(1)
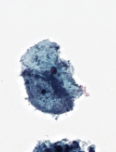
Cervical Pap test under the microscope.
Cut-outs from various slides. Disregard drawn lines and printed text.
{"finding": "Gardnerella vaginalis", "category": "organism"}
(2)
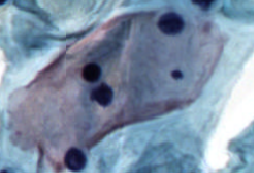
{"finding": "keratotic change", "category": "non-neoplastic finding"}
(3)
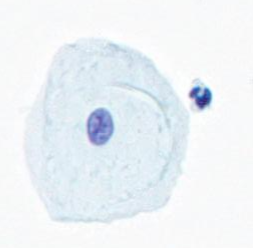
{"finding": "intermediate squamous cell(s)", "category": "normal cellular component"}
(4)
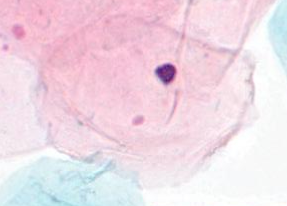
{"finding": "superficial squamous cell(s)", "category": "normal cellular component"}
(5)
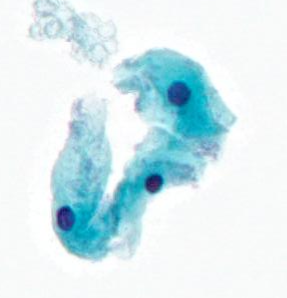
{"finding": "intermediate squamous cell(s)", "category": "normal cellular component"}
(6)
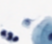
{"finding": "Trichomonas vaginalis", "category": "organism"}
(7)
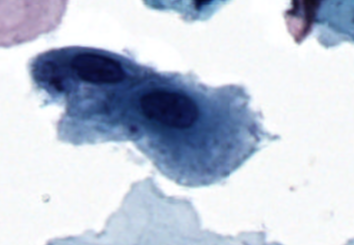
{"finding": "squamous metaplasia", "category": "non-neoplastic finding"}
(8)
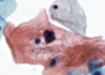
{"finding": "LSIL", "category": "epithelial cell abnormality, squamous"}